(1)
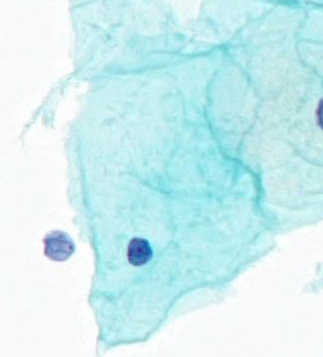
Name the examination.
Pap test, light microscopy.
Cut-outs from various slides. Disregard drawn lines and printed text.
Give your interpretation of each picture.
Superficial squamous cell(s).
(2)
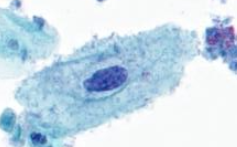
Interpretation: low-grade squamous intraepithelial lesion (LSIL).
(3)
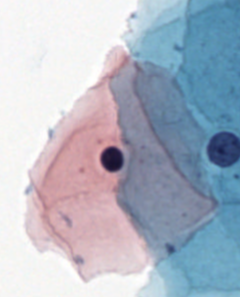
Seen here: superficial squamous cell(s) (category: normal cellular component).
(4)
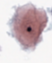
Superficial squamous cell(s). Category: normal cellular component.
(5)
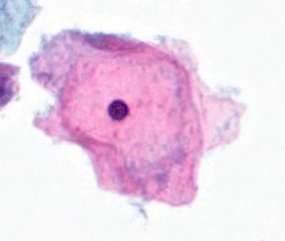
This shows superficial squamous cell(s).
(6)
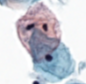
Seen here: superficial squamous cell(s) (category: normal cellular component).
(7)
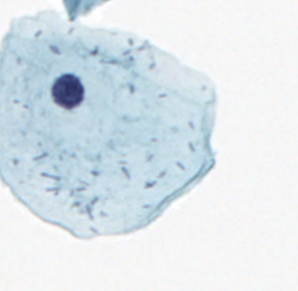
Intermediate squamous cell(s). Category: normal cellular component.
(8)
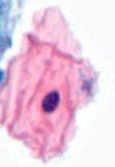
Superficial squamous cell(s).